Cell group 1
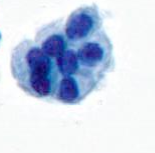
Gynecologic cytology (Pap test).
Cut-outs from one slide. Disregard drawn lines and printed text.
{"finding": "endocervical cell(s)", "category": "normal cellular component"}
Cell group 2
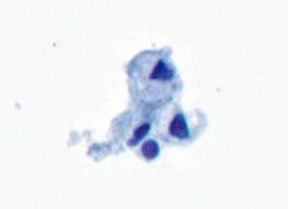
{"finding": "histiocyte(s)"}
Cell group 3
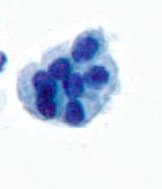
{"finding": "endocervical cell(s)", "category": "normal cellular component"}
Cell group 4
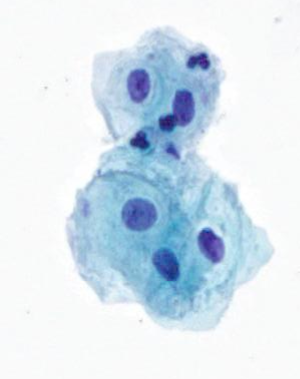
{"finding": "intermediate squamous cell(s)", "category": "normal cellular component"}